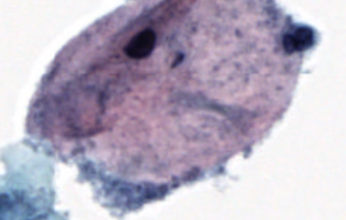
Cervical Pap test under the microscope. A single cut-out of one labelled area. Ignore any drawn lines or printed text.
Superficial squamous cell(s). Category: normal cellular component.